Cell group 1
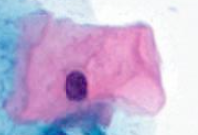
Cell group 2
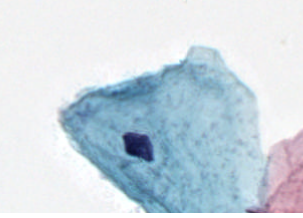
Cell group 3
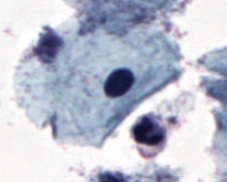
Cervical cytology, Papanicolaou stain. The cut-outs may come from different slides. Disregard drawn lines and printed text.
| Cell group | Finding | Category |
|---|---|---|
| 1 | superficial squamous cell(s) | normal cellular component |
| 2 | intermediate squamous cell(s) | normal cellular component |
| 3 | superficial squamous cell(s) | normal cellular component |